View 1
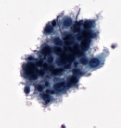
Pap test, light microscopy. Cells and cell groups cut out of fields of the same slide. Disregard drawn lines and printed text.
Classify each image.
The finding here is high-grade squamous intraepithelial lesion (HSIL).
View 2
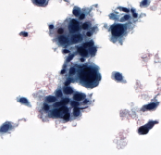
Read as squamous cell carcinoma.
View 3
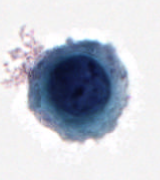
High-grade squamous intraepithelial lesion (HSIL).
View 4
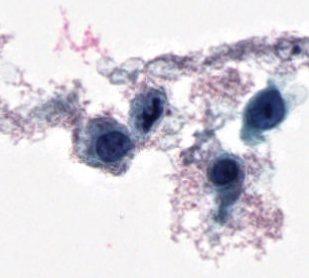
Interpretation: high-grade squamous intraepithelial lesion (HSIL).
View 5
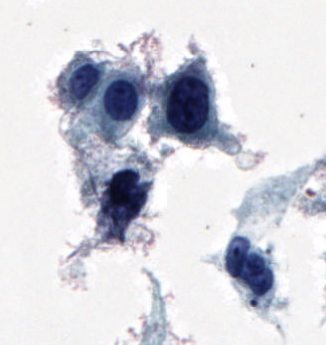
Interpretation: high-grade squamous intraepithelial lesion (HSIL).
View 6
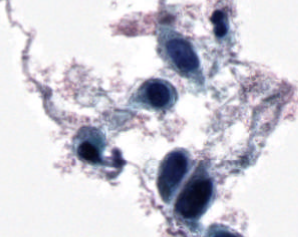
Seen here: high-grade squamous intraepithelial lesion (HSIL) (category: epithelial cell abnormality, squamous).
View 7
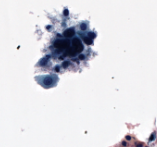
Seen here: squamous cell carcinoma (category: epithelial cell abnormality, squamous).
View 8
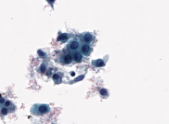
The finding here is ASC-H.